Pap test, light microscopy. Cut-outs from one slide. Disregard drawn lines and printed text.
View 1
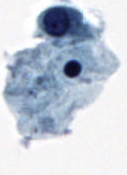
{"finding": "superficial squamous cell(s)", "category": "normal cellular component"}
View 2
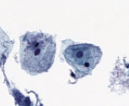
{"finding": "Gardnerella vaginalis", "category": "organism"}
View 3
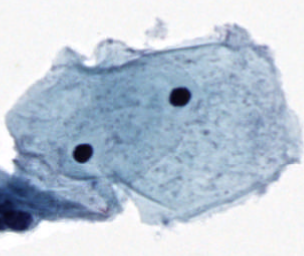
{"finding": "superficial squamous cell(s)", "category": "normal cellular component"}
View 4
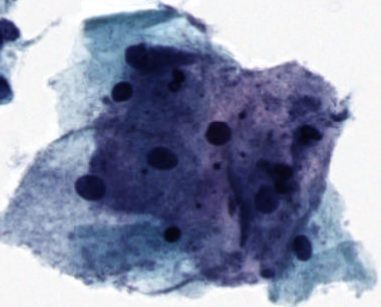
{"finding": "Gardnerella vaginalis", "category": "organism"}
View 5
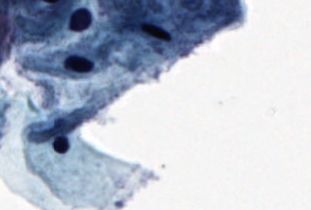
{"finding": "intermediate squamous cell(s)", "category": "normal cellular component"}